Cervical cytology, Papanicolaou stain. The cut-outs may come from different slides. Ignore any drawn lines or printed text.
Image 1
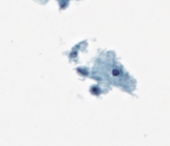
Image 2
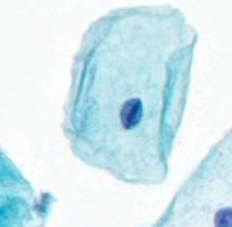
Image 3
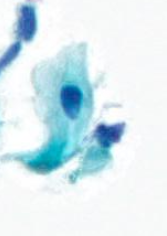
Image 1: Trichomonas vaginalis
Image 2: intermediate squamous cell(s)
Image 3: squamous metaplasia